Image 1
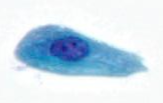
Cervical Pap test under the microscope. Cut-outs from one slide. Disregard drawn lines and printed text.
The finding here is squamous metaplasia.
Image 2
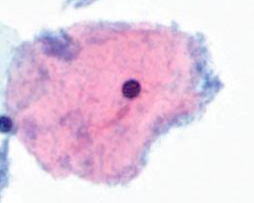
This shows superficial squamous cell(s).
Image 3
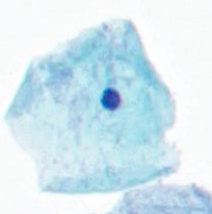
The finding here is intermediate squamous cell(s).
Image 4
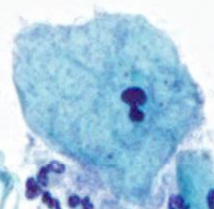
Gardnerella vaginalis (shift in flora suggestive of bacterial vaginosis). Category: organism.
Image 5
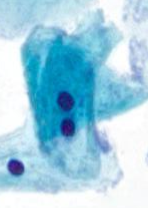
Intermediate squamous cell(s). Category: normal cellular component.
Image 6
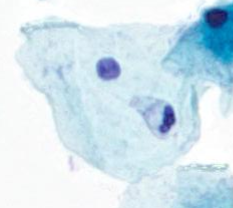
Seen here: intermediate squamous cell(s) (category: normal cellular component).